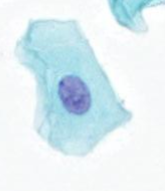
Cervical cytology, Papanicolaou stain.
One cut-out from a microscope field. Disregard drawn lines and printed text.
This shows intermediate squamous cell(s).